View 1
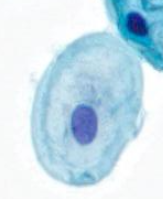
Cervical Pap test under the microscope.
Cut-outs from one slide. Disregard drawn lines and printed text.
{"finding": "parabasal cell(s)", "category": "normal cellular component"}
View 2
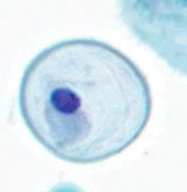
{"finding": "intermediate squamous cell(s)", "category": "normal cellular component"}
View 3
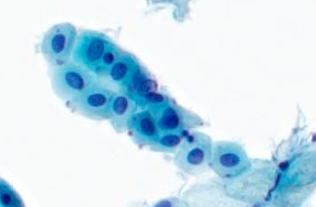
{"finding": "squamous metaplasia", "category": "non-neoplastic finding"}
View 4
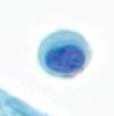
{"finding": "parabasal cell(s)", "category": "normal cellular component"}